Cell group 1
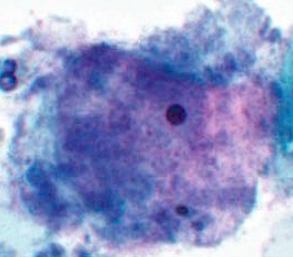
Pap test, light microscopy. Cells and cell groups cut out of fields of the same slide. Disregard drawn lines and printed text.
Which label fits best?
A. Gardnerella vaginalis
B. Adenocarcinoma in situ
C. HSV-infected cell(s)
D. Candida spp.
A. Gardnerella vaginalis
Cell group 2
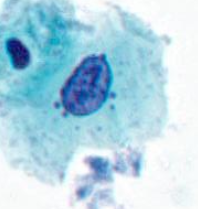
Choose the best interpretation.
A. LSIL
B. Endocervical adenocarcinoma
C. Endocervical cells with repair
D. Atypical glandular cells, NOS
A. LSIL